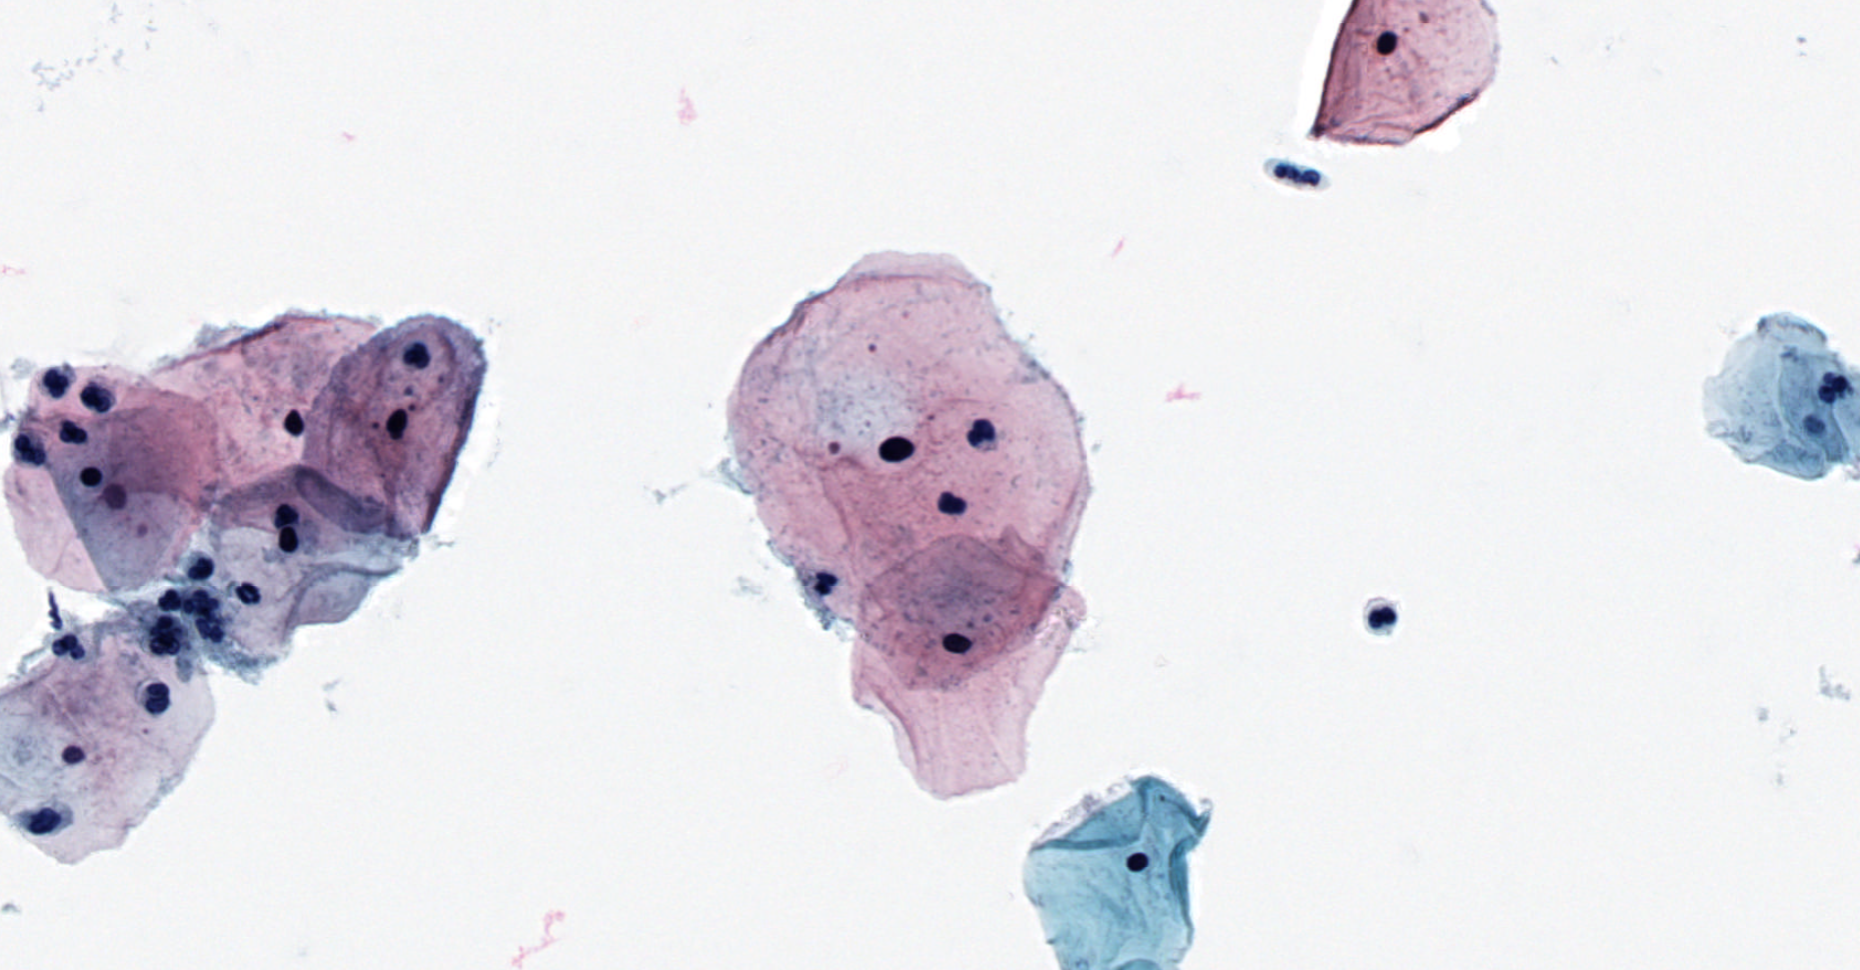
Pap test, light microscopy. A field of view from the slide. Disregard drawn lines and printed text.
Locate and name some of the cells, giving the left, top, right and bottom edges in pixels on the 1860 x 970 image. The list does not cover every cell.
1. Polymorphonuclear neutrophil(s): left=0, top=351, right=127, bottom=482
2. Polymorphonuclear neutrophil(s): left=0, top=740, right=122, bottom=877
3. Polymorphonuclear neutrophil(s): left=100, top=528, right=284, bottom=678
4. Superficial squamous cell(s): left=151, top=259, right=496, bottom=672
5. Superficial squamous cell(s): left=625, top=204, right=1283, bottom=970
6. Polymorphonuclear neutrophil(s): left=758, top=563, right=859, bottom=630
7. Superficial squamous cell(s): left=1226, top=0, right=1558, bottom=213
8. Polymorphonuclear neutrophil(s): left=1228, top=125, right=1366, bottom=233
9. Polymorphonuclear neutrophil(s): left=1268, top=534, right=1469, bottom=698
10. Intermediate squamous cell(s): left=1643, top=246, right=1860, bottom=532